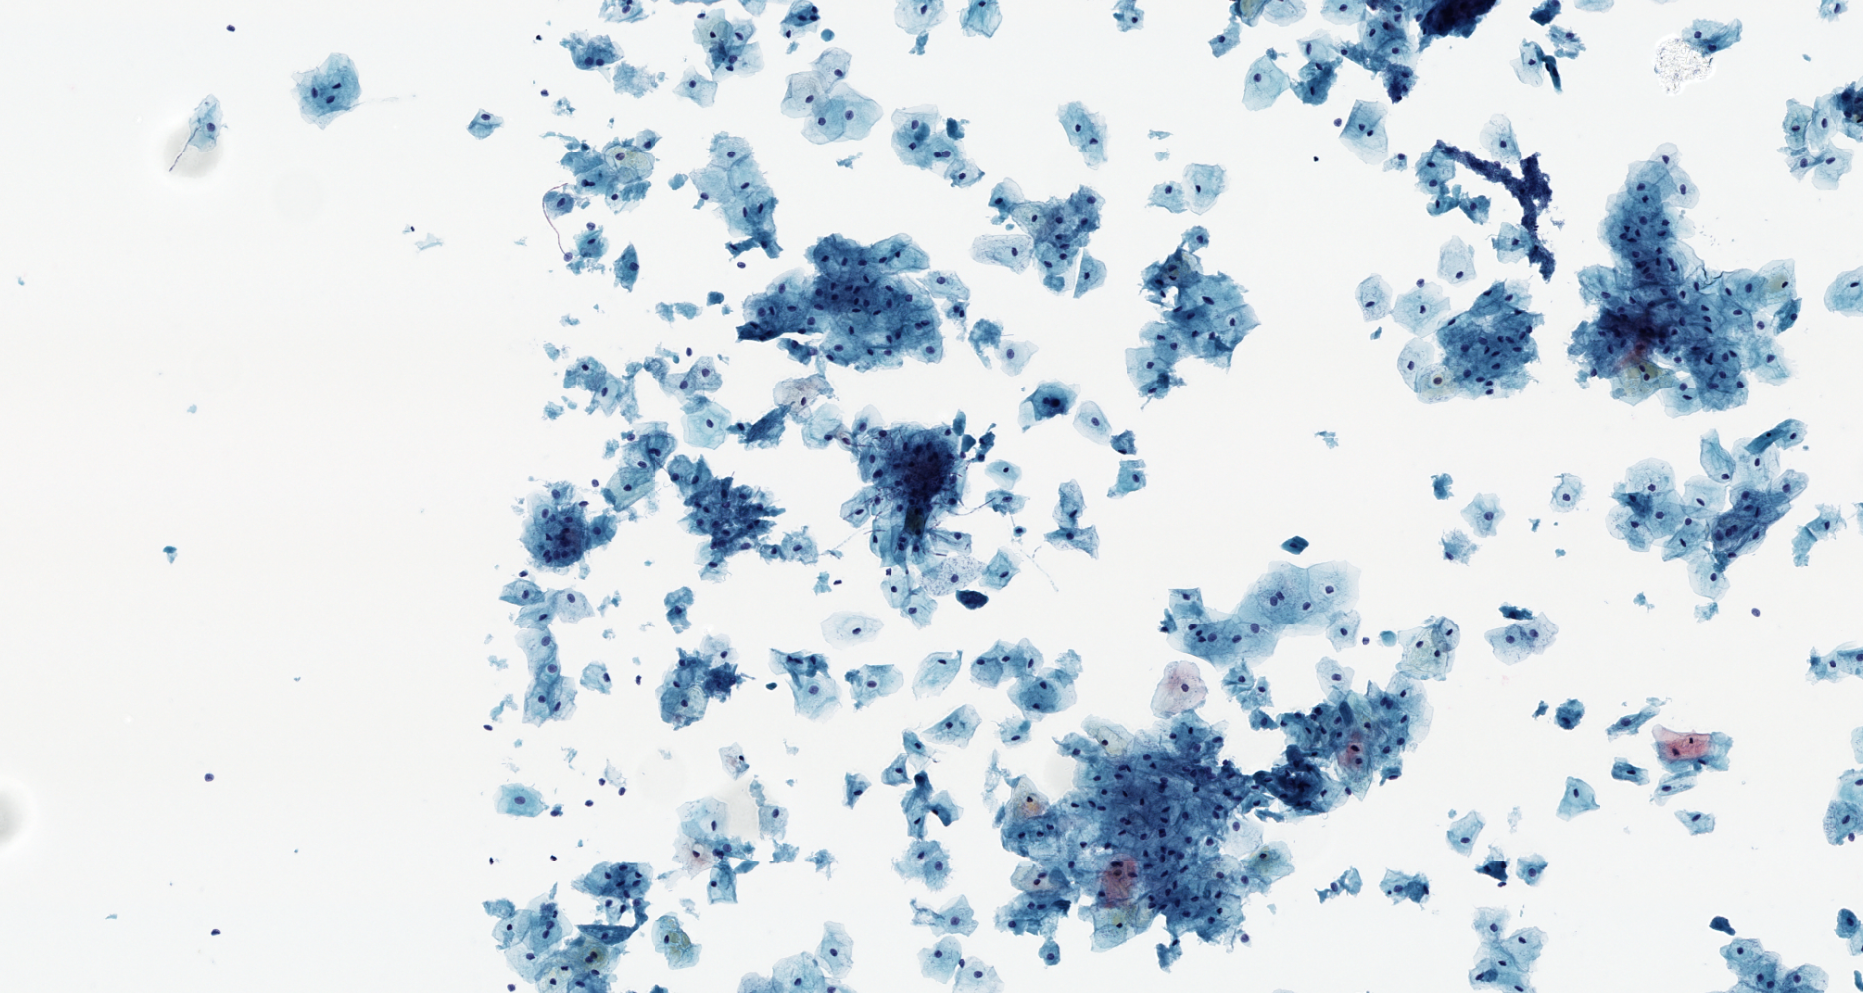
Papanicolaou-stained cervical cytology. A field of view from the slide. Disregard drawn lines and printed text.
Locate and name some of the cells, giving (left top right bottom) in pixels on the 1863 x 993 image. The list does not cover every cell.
- (163 111 220 182): Candida spp.
- (537 169 592 266): Candida spp.
- (717 461 787 533): Candida spp.
- (774 46 891 158): superficial squamous cell(s)
- (808 413 1063 606): Candida spp.